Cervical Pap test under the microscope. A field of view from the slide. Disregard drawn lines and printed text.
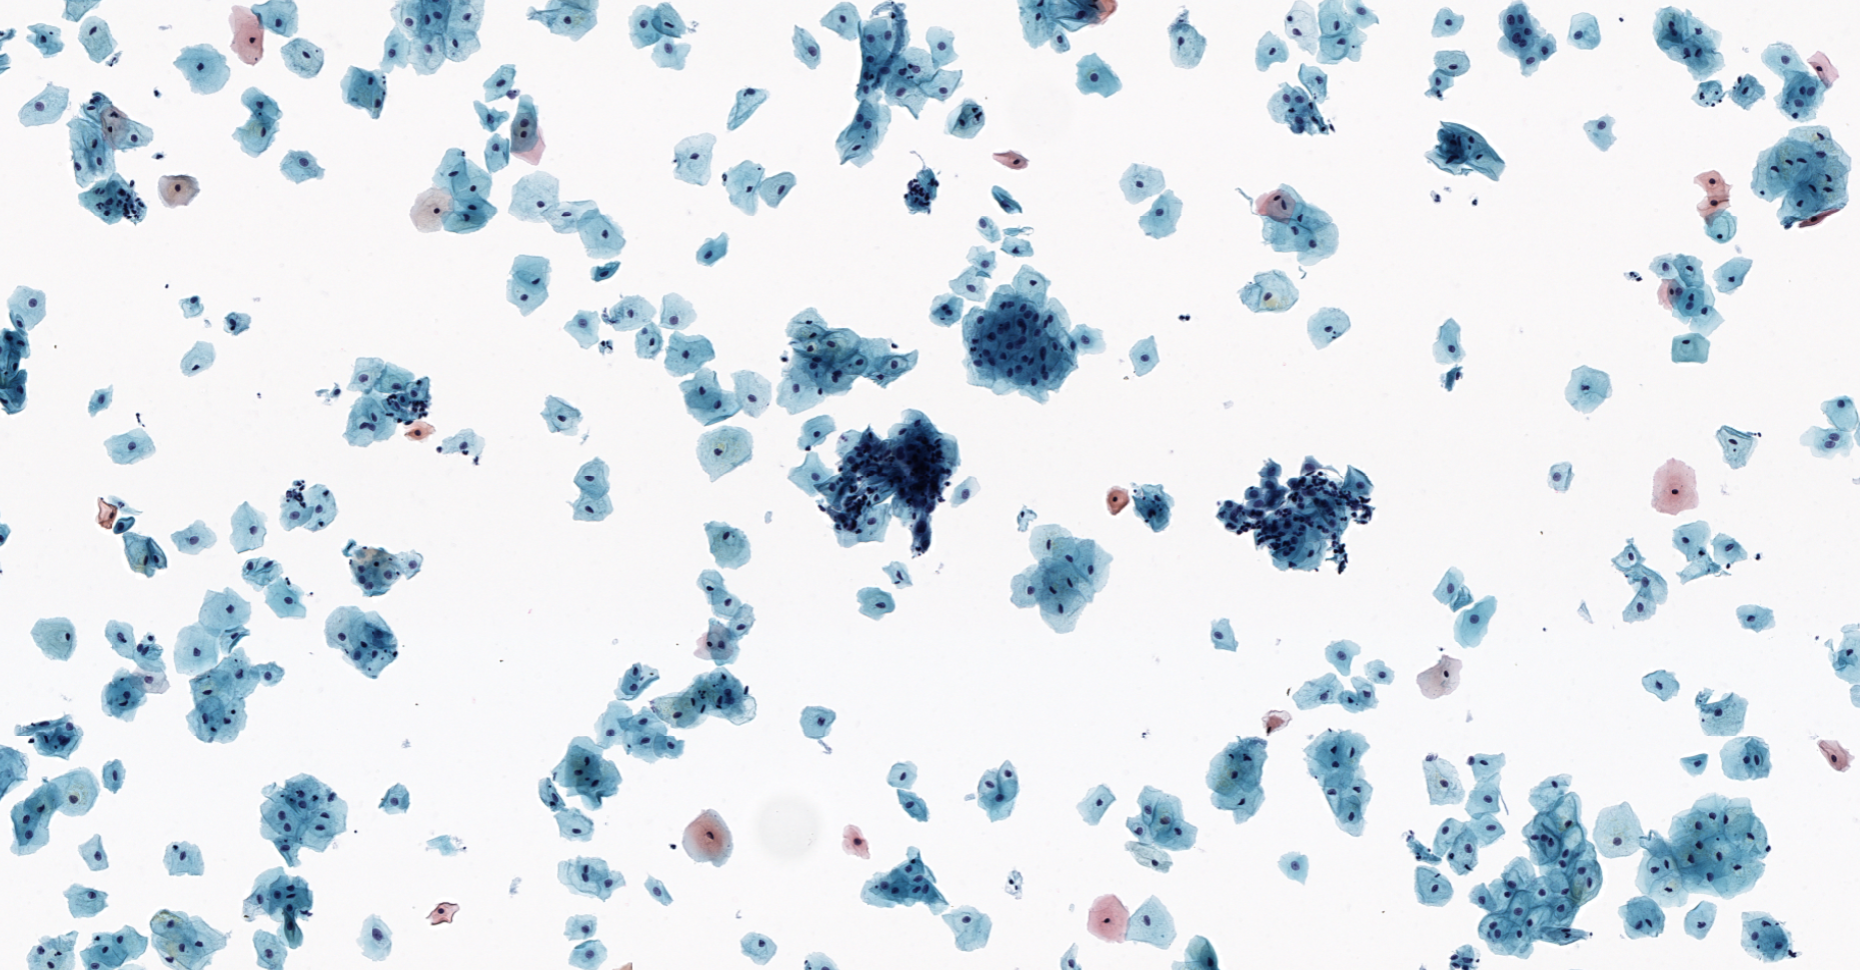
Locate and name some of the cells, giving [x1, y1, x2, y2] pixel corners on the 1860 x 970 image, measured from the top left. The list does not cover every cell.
Atypical squamous cells, cannot exclude HSIL (ASC-H) at [787, 405, 1010, 571]